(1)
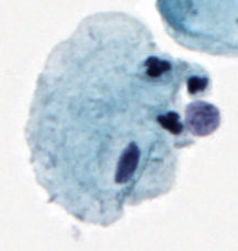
Cervical cytology, Papanicolaou stain.
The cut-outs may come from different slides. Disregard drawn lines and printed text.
This shows intermediate squamous cell(s).
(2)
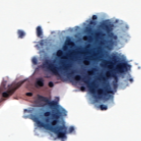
Interpretation: Gardnerella vaginalis.
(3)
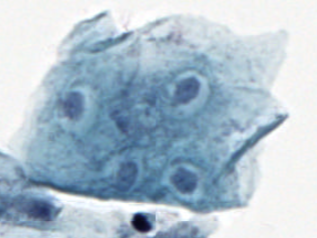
This shows squamous cell(s) with a perinuclear halo.
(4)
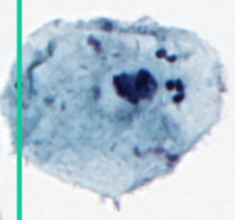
This shows squamous cell(s) with repair.
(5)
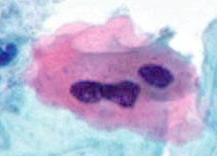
This shows LSIL.
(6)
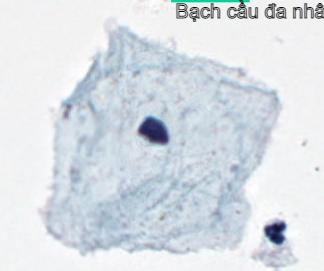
Intermediate squamous cell(s).
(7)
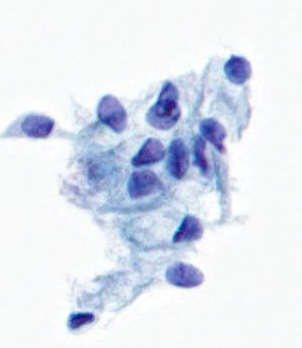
Read as endocervical cell(s).
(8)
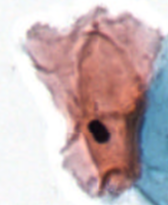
This shows superficial squamous cell(s).